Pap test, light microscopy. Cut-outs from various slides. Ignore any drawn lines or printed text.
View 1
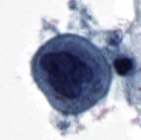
{"finding": "ASC-H", "category": "epithelial cell abnormality, squamous"}
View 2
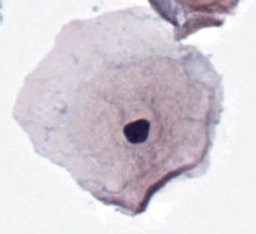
{"finding": "superficial squamous cell(s)", "category": "normal cellular component"}
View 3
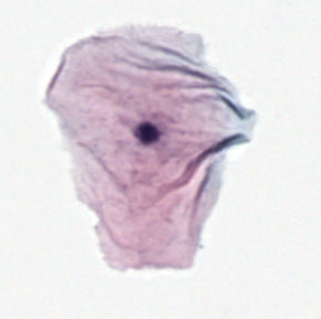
{"finding": "superficial squamous cell(s)", "category": "normal cellular component"}
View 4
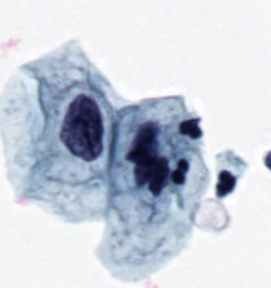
{"finding": "ASC-H", "category": "epithelial cell abnormality, squamous"}
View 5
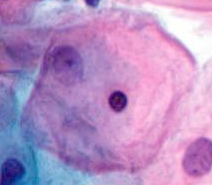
{"finding": "superficial squamous cell(s)", "category": "normal cellular component"}